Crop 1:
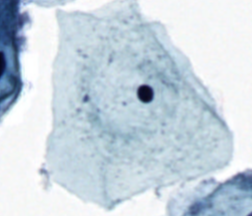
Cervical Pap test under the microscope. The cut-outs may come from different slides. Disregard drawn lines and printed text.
This shows superficial squamous cell(s).
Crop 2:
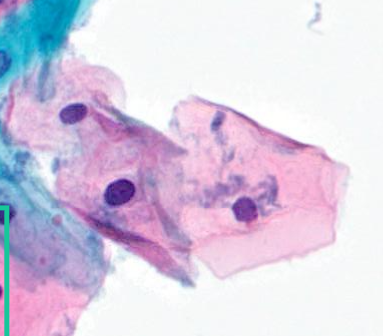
Read as superficial squamous cell(s).
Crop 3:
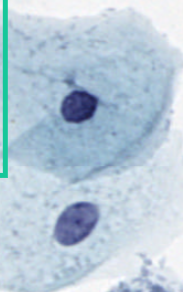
Seen here: intermediate squamous cell(s) (category: normal cellular component).
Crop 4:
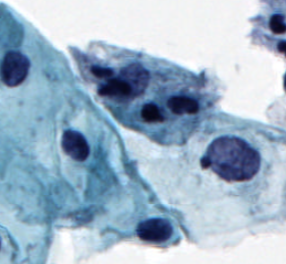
ASC-US. Category: epithelial cell abnormality, squamous.
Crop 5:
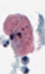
The finding here is superficial squamous cell(s).
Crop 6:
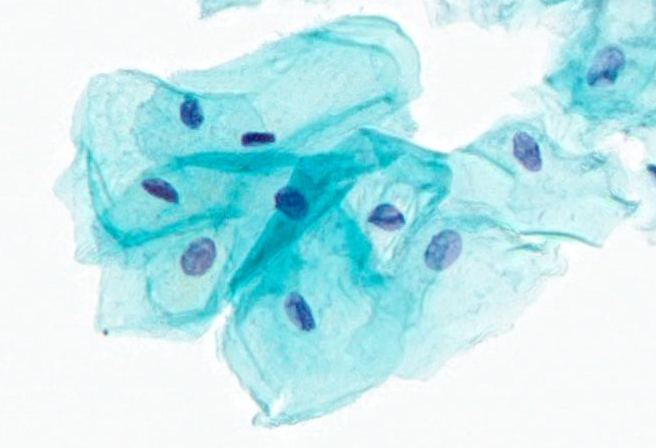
Read as intermediate squamous cell(s).